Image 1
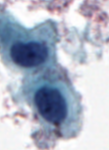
Gynecologic cytology (Pap test).
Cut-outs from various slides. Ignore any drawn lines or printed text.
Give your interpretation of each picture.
Interpretation: parabasal cell(s).
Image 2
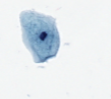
Read as intermediate squamous cell(s).
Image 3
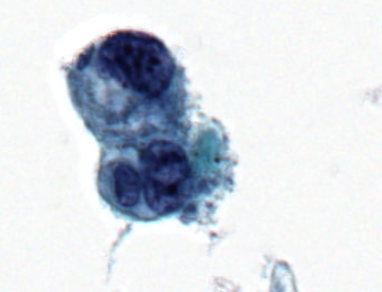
This shows atypical glandular cells, favor neoplastic.
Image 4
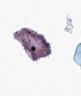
Keratotic change. Category: non-neoplastic finding.
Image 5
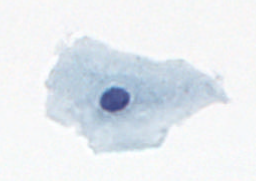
Seen here: intermediate squamous cell(s) (category: normal cellular component).